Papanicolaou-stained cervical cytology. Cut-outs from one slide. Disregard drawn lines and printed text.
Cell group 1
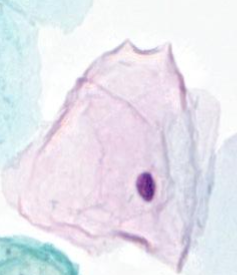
Finding: superficial squamous cell(s)
Category: normal cellular component
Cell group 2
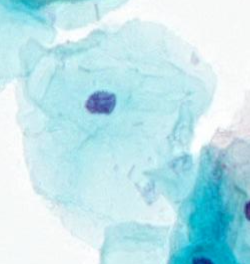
Finding: intermediate squamous cell(s)
Category: normal cellular component
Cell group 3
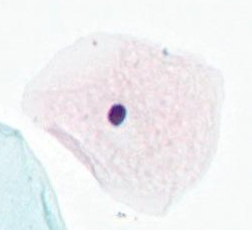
Finding: superficial squamous cell(s)
Category: normal cellular component
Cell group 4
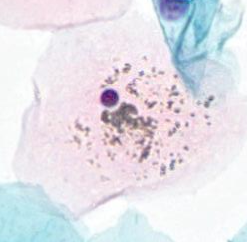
Finding: superficial squamous cell(s)
Category: normal cellular component
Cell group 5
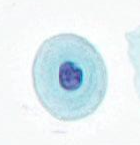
Finding: squamous metaplasia
Category: non-neoplastic finding
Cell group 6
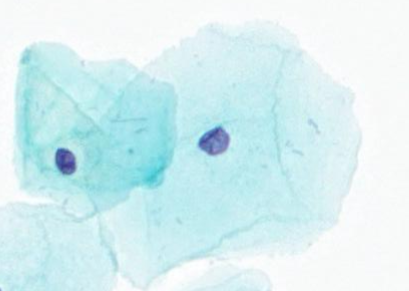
Finding: intermediate squamous cell(s)
Category: normal cellular component
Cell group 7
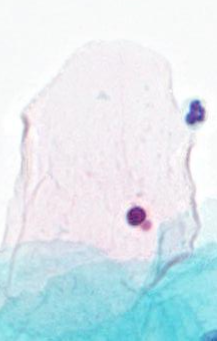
Finding: superficial squamous cell(s)
Category: normal cellular component
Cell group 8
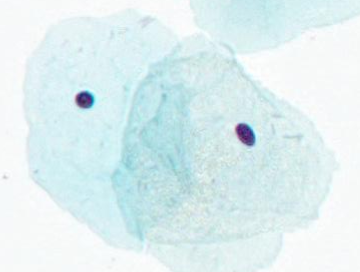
Finding: superficial squamous cell(s)
Category: normal cellular component